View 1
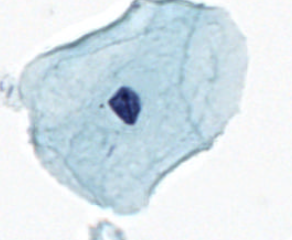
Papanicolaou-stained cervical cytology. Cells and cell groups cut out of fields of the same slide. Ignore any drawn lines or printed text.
Intermediate squamous cell(s).
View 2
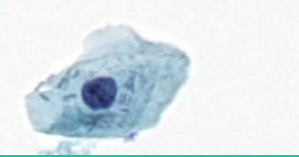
Read as atypical squamous cells of undetermined significance (ASC-US).
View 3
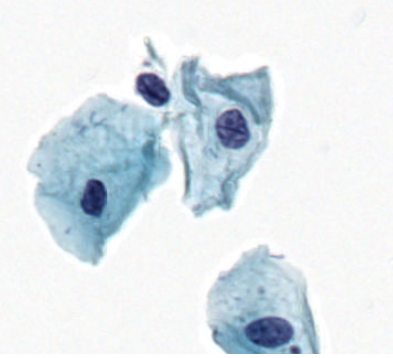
Intermediate squamous cell(s). Category: normal cellular component.
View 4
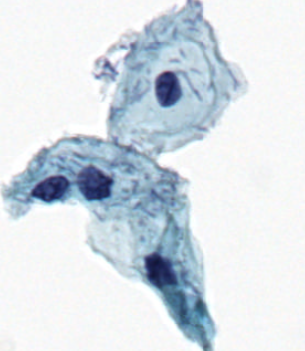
This shows atypical squamous cells of undetermined significance (ASC-US).